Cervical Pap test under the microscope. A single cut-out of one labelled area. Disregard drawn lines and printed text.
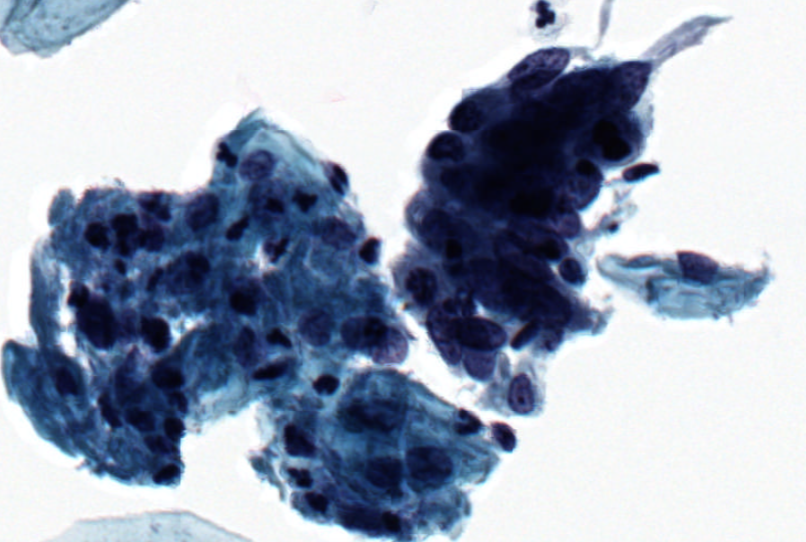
Seen here: atypical endocervical cells, favor neoplastic (category: epithelial cell abnormality, glandular).